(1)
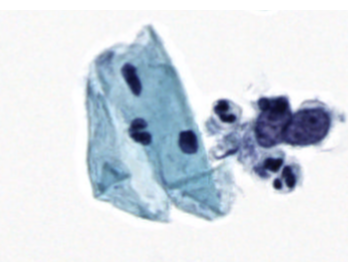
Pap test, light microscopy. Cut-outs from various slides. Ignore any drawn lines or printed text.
Finding: intermediate squamous cell(s)
Category: normal cellular component
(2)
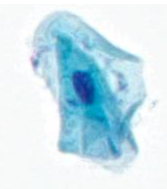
Finding: intermediate squamous cell(s)
Category: normal cellular component